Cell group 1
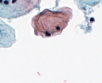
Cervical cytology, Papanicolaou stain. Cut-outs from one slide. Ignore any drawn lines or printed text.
Read as superficial squamous cell(s).
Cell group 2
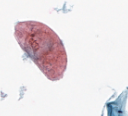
This shows keratotic change.
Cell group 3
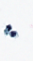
Read as polymorphonuclear neutrophil(s).